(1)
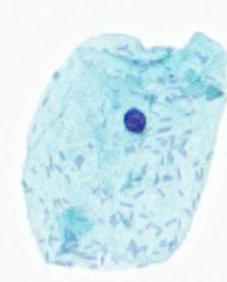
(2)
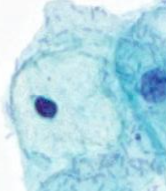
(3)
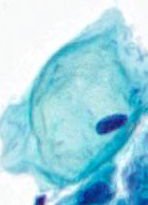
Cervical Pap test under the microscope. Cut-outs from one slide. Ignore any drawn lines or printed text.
Image 1: superficial squamous cell(s)
Image 2: superficial squamous cell(s)
Image 3: superficial squamous cell(s)